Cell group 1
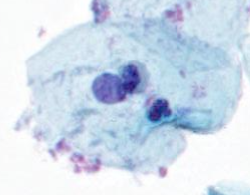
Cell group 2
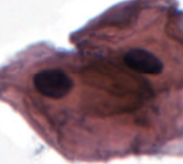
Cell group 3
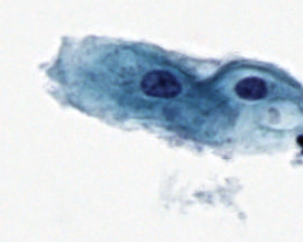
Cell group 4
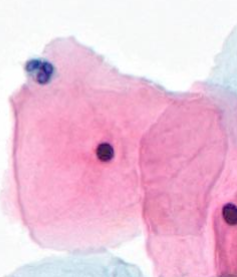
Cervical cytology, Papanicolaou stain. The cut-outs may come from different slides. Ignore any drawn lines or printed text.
Cell group 1: intermediate squamous cell(s)
Cell group 2: atypical squamous cells of undetermined significance (ASC-US)
Cell group 3: squamous cell(s) with repair
Cell group 4: superficial squamous cell(s)